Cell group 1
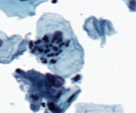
Pap test, light microscopy.
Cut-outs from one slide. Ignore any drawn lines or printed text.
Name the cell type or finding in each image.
Read as polymorphonuclear neutrophil(s).
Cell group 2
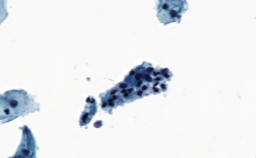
This shows polymorphonuclear neutrophil(s).
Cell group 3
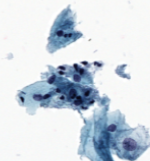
This shows polymorphonuclear neutrophil(s).